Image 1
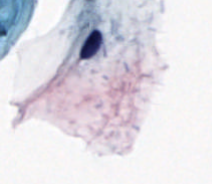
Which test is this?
Papanicolaou-stained cervical cytology.
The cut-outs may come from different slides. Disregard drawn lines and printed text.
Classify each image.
Seen here: superficial squamous cell(s) (category: normal cellular component).
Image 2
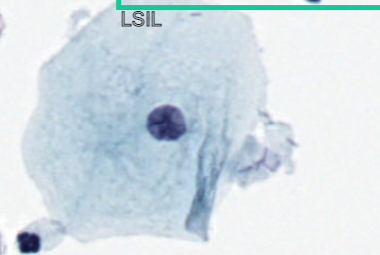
The finding here is intermediate squamous cell(s).